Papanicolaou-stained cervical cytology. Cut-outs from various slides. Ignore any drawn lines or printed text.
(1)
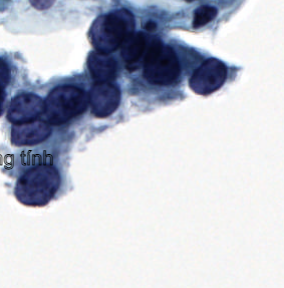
Interpretation: ASC-H.
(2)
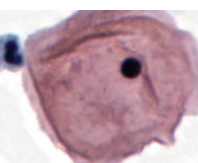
Superficial squamous cell(s). Category: normal cellular component.
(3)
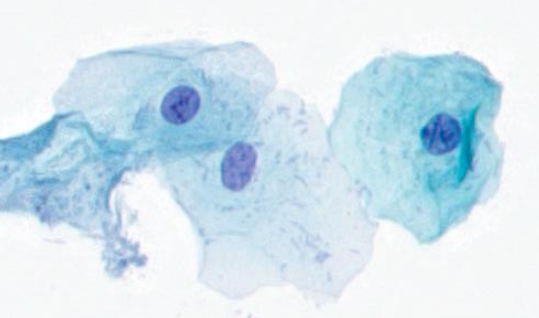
The finding here is intermediate squamous cell(s).
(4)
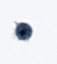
Read as parabasal cell(s).
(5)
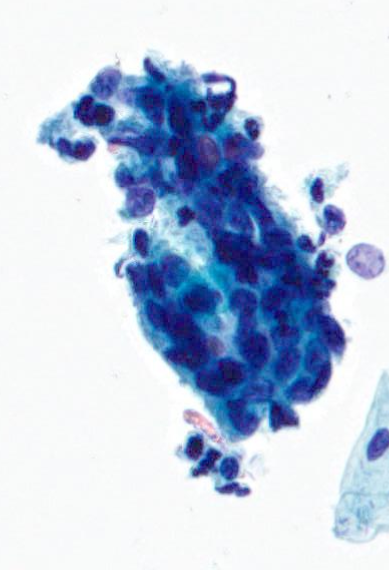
This shows endocervical cell(s).